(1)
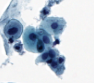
Pap test, light microscopy.
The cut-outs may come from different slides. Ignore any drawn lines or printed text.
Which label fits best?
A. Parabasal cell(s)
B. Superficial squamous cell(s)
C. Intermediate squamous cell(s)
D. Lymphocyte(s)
A. Parabasal cell(s)
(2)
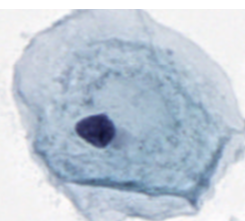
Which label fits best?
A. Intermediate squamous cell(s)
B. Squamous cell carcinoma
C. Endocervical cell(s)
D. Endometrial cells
A. Intermediate squamous cell(s)
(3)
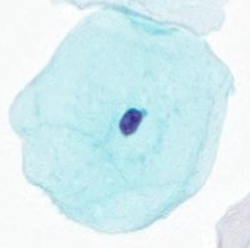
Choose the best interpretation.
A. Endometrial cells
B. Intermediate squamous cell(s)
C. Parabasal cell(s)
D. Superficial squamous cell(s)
D. Superficial squamous cell(s)